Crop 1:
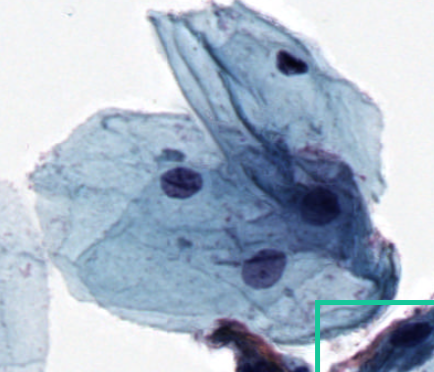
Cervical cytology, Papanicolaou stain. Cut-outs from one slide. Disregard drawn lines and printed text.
Seen here: intermediate squamous cell(s) (category: normal cellular component).
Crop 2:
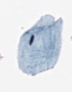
Seen here: intermediate squamous cell(s) (category: normal cellular component).